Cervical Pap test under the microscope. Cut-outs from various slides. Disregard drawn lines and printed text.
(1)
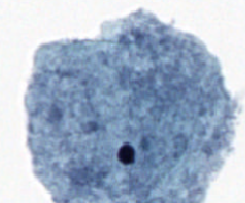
Seen here: Gardnerella vaginalis (shift in flora suggestive of bacterial vaginosis) (category: organism).
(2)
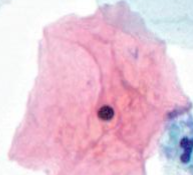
Read as superficial squamous cell(s).
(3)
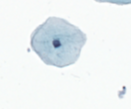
Intermediate squamous cell(s). Category: normal cellular component.
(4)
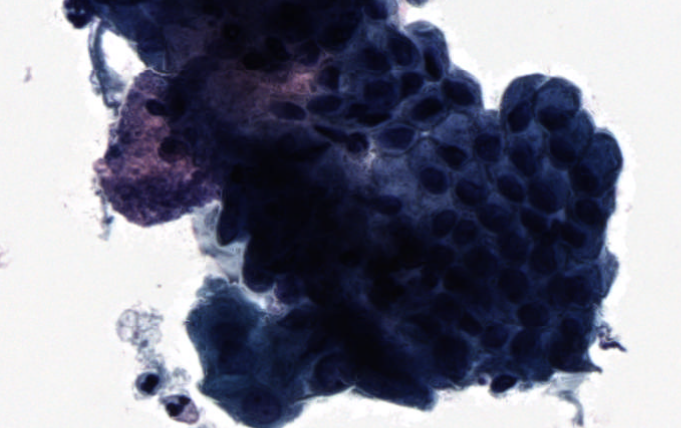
Seen here: endocervical glandular cell(s) (category: normal cellular component).
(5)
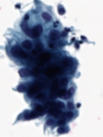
Read as endocervical glandular cell(s).
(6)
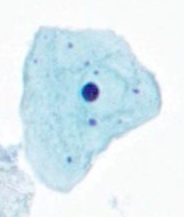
The finding here is superficial squamous cell(s).
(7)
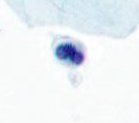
Interpretation: polymorphonuclear neutrophil(s).
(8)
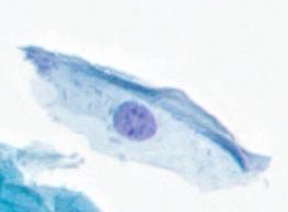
This shows intermediate squamous cell(s).